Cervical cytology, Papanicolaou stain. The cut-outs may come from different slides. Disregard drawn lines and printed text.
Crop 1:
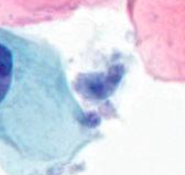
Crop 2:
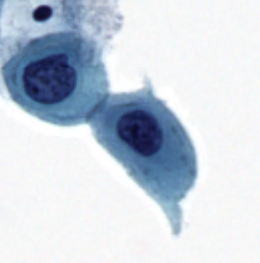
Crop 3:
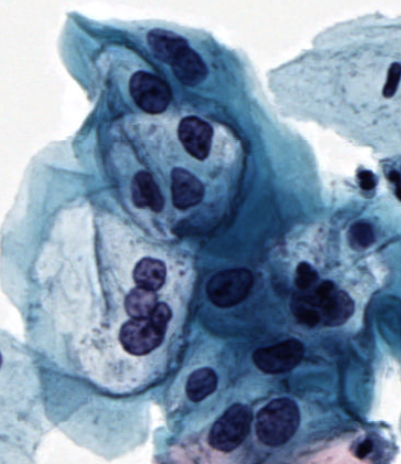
Crop 1: Trichomonas vaginalis
Crop 2: ASC-H
Crop 3: low-grade squamous intraepithelial lesion (LSIL)